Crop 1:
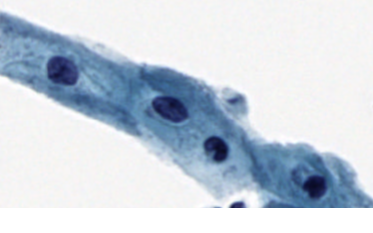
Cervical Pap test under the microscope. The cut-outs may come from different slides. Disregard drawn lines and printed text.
Finding: intermediate squamous cell(s)
Category: normal cellular component
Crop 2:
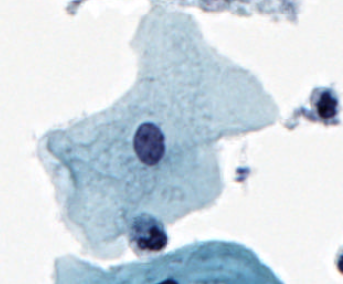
Finding: intermediate squamous cell(s)
Category: normal cellular component
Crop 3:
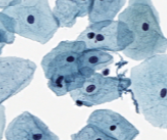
Finding: intermediate squamous cell(s)
Category: normal cellular component
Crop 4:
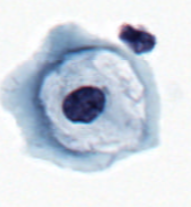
Finding: LSIL
Category: epithelial cell abnormality, squamous
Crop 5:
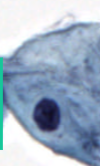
Finding: intermediate squamous cell(s)
Category: normal cellular component
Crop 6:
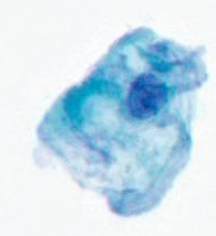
Finding: intermediate squamous cell(s)
Category: normal cellular component